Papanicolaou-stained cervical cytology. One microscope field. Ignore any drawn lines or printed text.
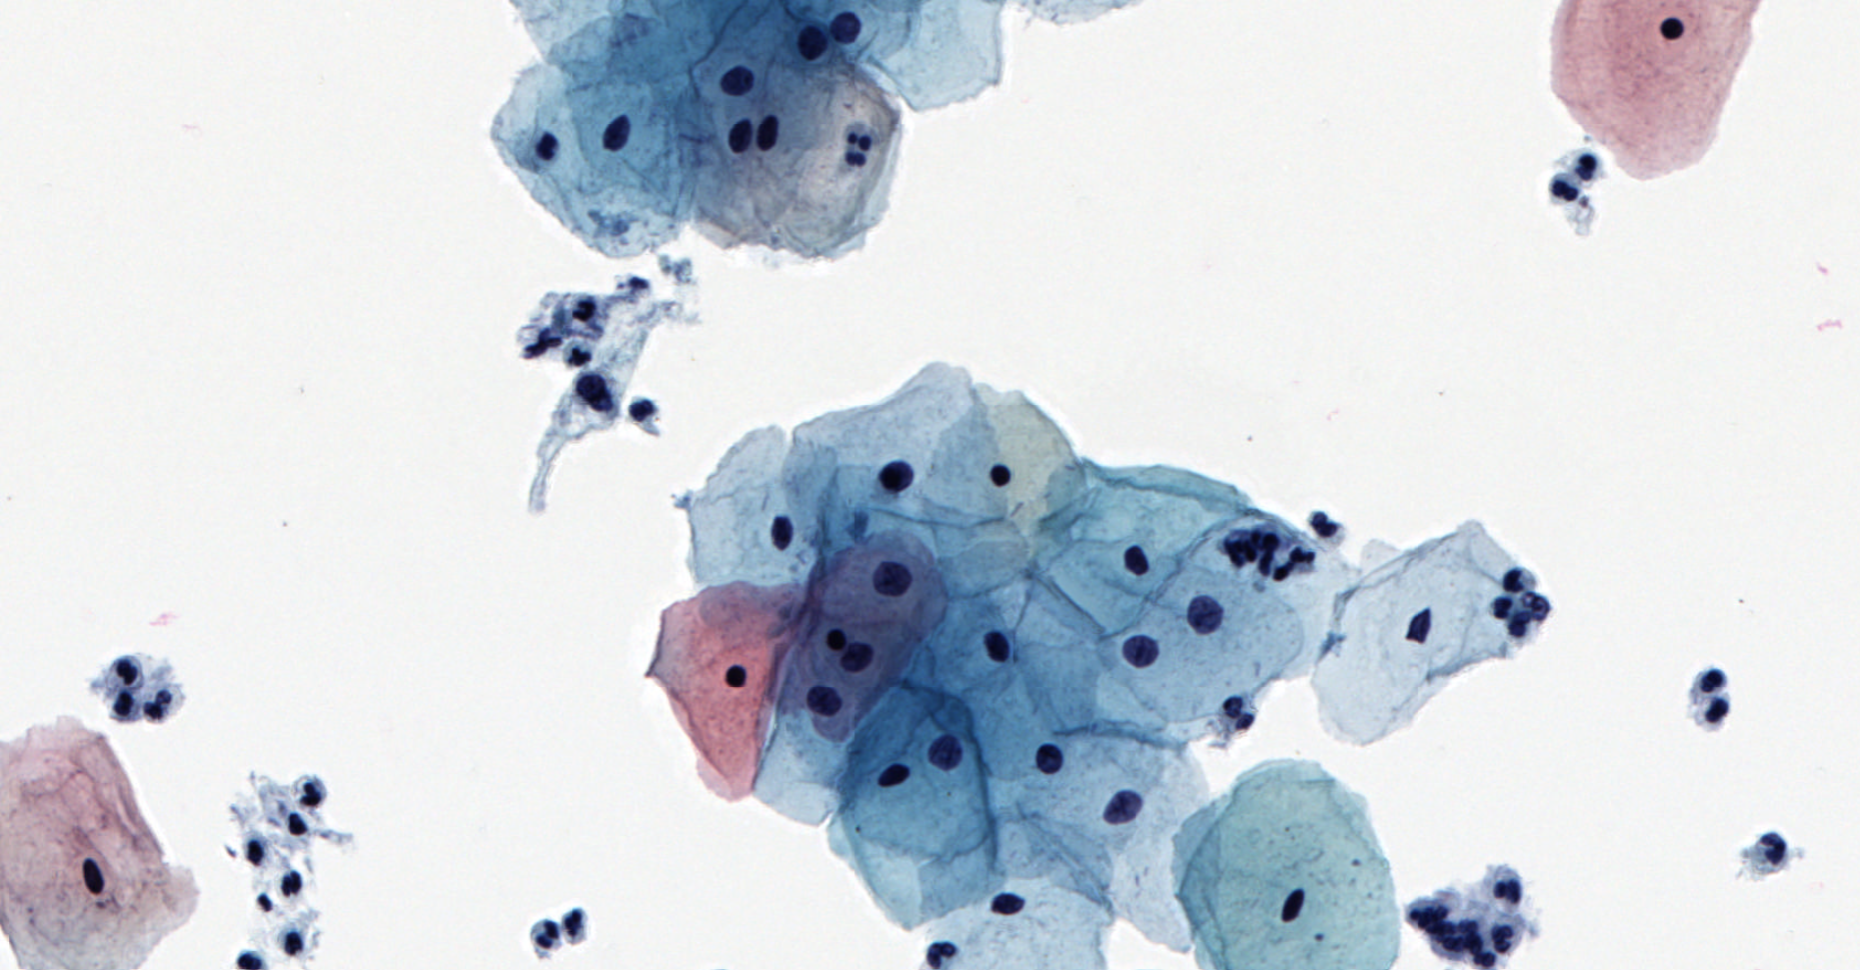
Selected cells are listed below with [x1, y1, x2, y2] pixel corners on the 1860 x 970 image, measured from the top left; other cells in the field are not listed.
Superficial squamous cell(s) at [0, 718, 194, 970]
Intermediate squamous cell(s) at [603, 362, 1657, 970]
Superficial squamous cell(s) at [1298, 512, 1563, 746]